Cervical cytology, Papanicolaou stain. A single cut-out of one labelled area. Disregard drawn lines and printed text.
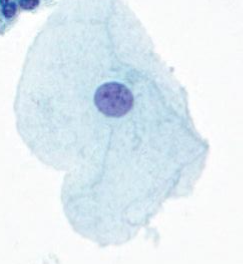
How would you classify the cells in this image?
This shows intermediate squamous cell(s).